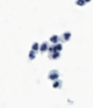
Cervical cytology, Papanicolaou stain.
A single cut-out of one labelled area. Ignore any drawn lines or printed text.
This shows polymorphonuclear neutrophil(s).